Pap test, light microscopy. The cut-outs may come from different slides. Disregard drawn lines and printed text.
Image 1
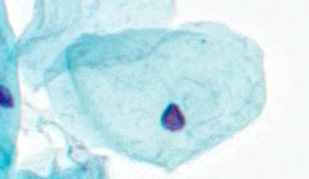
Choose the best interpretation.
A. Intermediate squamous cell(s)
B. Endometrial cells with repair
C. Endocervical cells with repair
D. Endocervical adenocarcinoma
A. Intermediate squamous cell(s)
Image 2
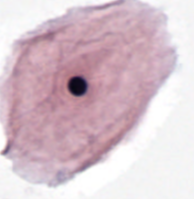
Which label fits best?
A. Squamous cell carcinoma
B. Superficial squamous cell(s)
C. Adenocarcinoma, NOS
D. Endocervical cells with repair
B. Superficial squamous cell(s)